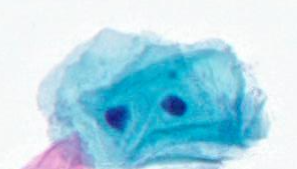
Papanicolaou-stained cervical cytology.
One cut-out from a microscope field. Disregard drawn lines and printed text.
Finding: superficial squamous cell(s)
Category: normal cellular component